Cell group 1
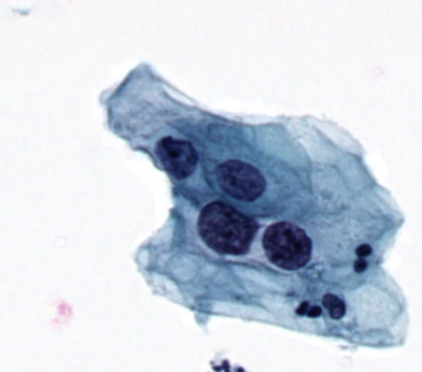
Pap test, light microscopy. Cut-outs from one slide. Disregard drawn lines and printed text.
The finding here is low-grade squamous intraepithelial lesion (LSIL).
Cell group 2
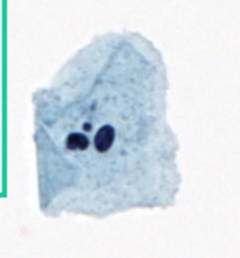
Read as intermediate squamous cell(s).
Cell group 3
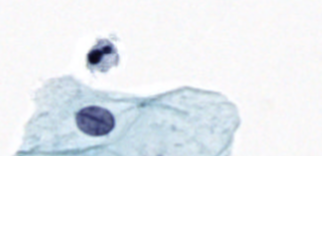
Interpretation: intermediate squamous cell(s).
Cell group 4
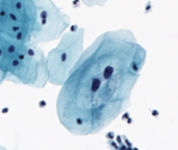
Atypical squamous cells of undetermined significance (ASC-US). Category: epithelial cell abnormality, squamous.
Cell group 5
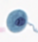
Interpretation: squamous metaplasia.